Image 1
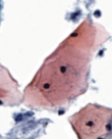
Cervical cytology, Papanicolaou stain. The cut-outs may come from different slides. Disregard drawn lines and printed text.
Finding: superficial squamous cell(s)
Category: normal cellular component
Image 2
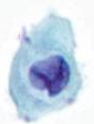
Finding: ASC-H
Category: epithelial cell abnormality, squamous
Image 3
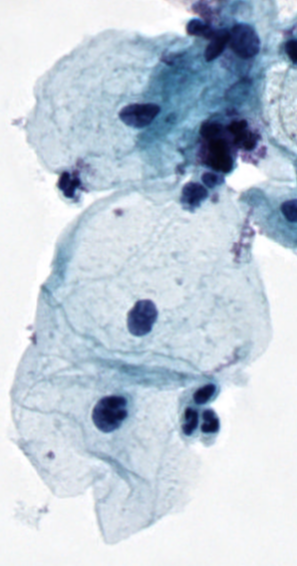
Finding: intermediate squamous cell(s)
Category: normal cellular component
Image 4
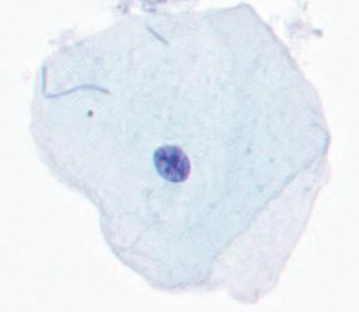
Finding: intermediate squamous cell(s)
Category: normal cellular component
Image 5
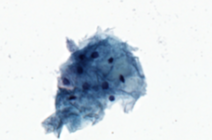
Finding: Gardnerella vaginalis (shift in flora suggestive of bacterial vaginosis)
Category: organism